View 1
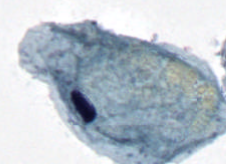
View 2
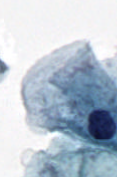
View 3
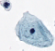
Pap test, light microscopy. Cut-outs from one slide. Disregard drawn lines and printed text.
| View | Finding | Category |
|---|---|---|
| 1 | intermediate squamous cell(s) | normal cellular component |
| 2 | intermediate squamous cell(s) | normal cellular component |
| 3 | intermediate squamous cell(s) | normal cellular component |